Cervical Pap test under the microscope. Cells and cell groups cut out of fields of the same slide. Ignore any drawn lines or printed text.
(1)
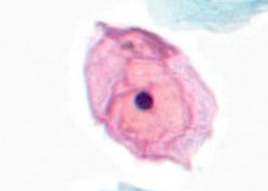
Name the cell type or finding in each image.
This shows superficial squamous cell(s).
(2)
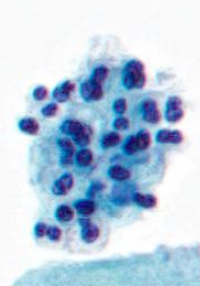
The finding here is polymorphonuclear neutrophil(s).
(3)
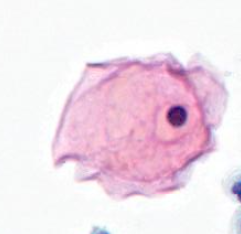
Seen here: superficial squamous cell(s) (category: normal cellular component).
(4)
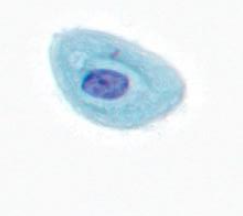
Read as atypical squamous cells of undetermined significance (ASC-US).
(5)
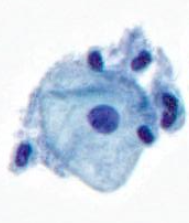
This shows atypical squamous cells of undetermined significance (ASC-US).
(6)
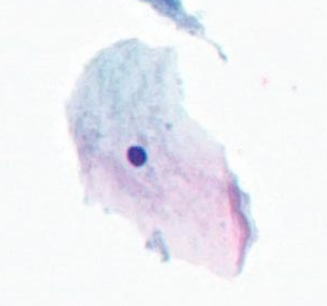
Superficial squamous cell(s).
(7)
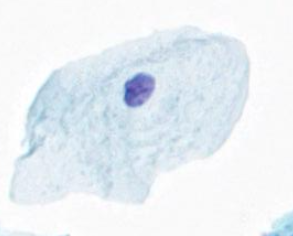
Interpretation: intermediate squamous cell(s).
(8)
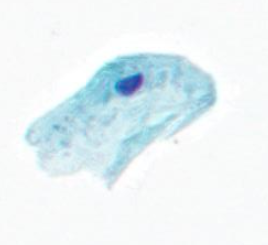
Intermediate squamous cell(s).